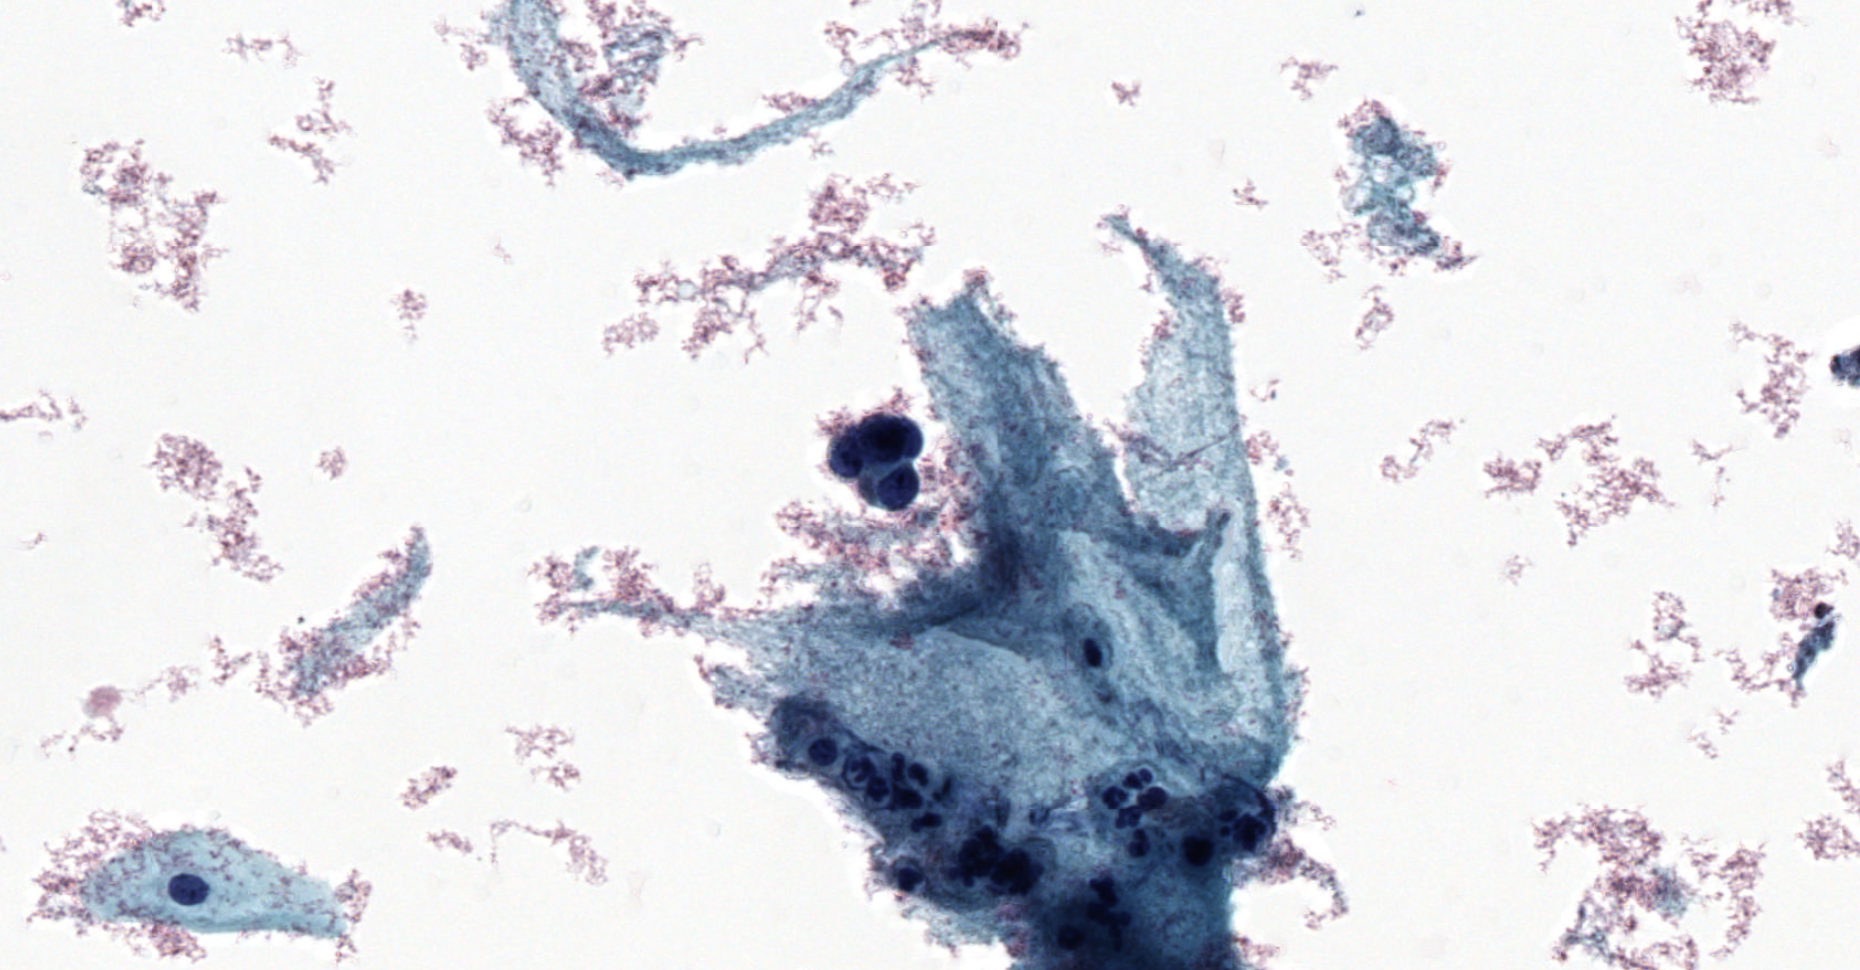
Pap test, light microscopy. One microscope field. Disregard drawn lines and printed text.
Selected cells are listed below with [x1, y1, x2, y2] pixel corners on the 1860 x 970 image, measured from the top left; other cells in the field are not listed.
- [61, 803, 376, 963]: intermediate squamous cell(s)